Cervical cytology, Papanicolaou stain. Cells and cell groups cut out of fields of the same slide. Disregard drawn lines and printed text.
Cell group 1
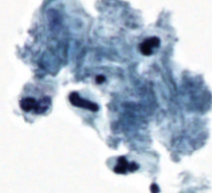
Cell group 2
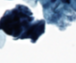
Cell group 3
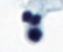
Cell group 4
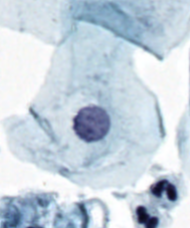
Cell group 1: polymorphonuclear neutrophil(s)
Cell group 2: polymorphonuclear neutrophil(s)
Cell group 3: polymorphonuclear neutrophil(s)
Cell group 4: intermediate squamous cell(s)